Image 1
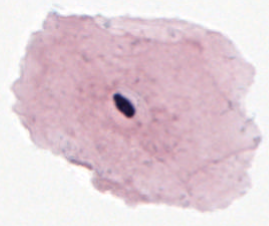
Cervical cytology, Papanicolaou stain.
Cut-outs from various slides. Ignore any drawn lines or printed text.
{"finding": "superficial squamous cell(s)", "category": "normal cellular component"}
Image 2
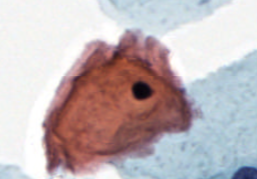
{"finding": "superficial squamous cell(s)", "category": "normal cellular component"}
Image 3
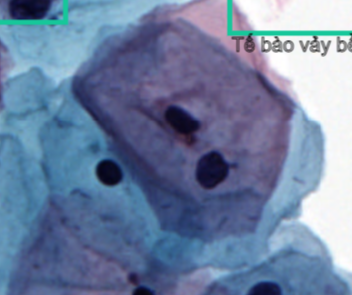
{"finding": "superficial squamous cell(s)", "category": "normal cellular component"}
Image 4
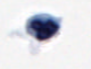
{"finding": "neutrophil(s)"}
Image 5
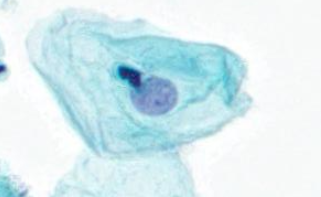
{"finding": "intermediate squamous cell(s)", "category": "normal cellular component"}
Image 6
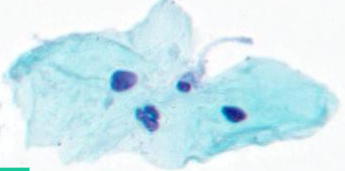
{"finding": "intermediate squamous cell(s)", "category": "normal cellular component"}
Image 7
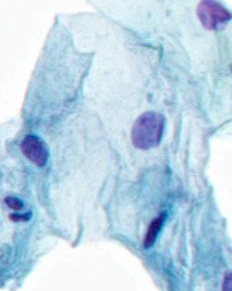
{"finding": "intermediate squamous cell(s)", "category": "normal cellular component"}
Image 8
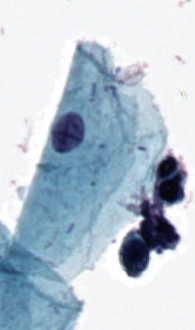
{"finding": "intermediate squamous cell(s)", "category": "normal cellular component"}